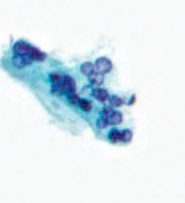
Cervical Pap test under the microscope.
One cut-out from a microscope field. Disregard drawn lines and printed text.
Read as polymorphonuclear neutrophil(s).